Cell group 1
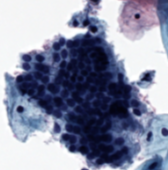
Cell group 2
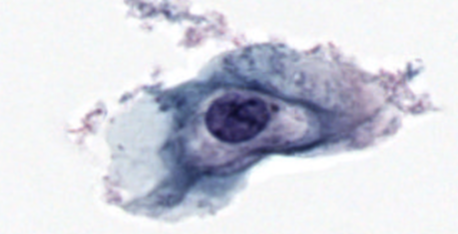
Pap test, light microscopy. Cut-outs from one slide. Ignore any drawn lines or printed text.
Cell group 1: endocervical glandular cell(s)
Cell group 2: low-grade squamous intraepithelial lesion (LSIL)